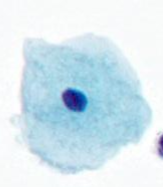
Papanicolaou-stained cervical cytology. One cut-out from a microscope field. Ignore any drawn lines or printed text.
This shows superficial squamous cell(s).